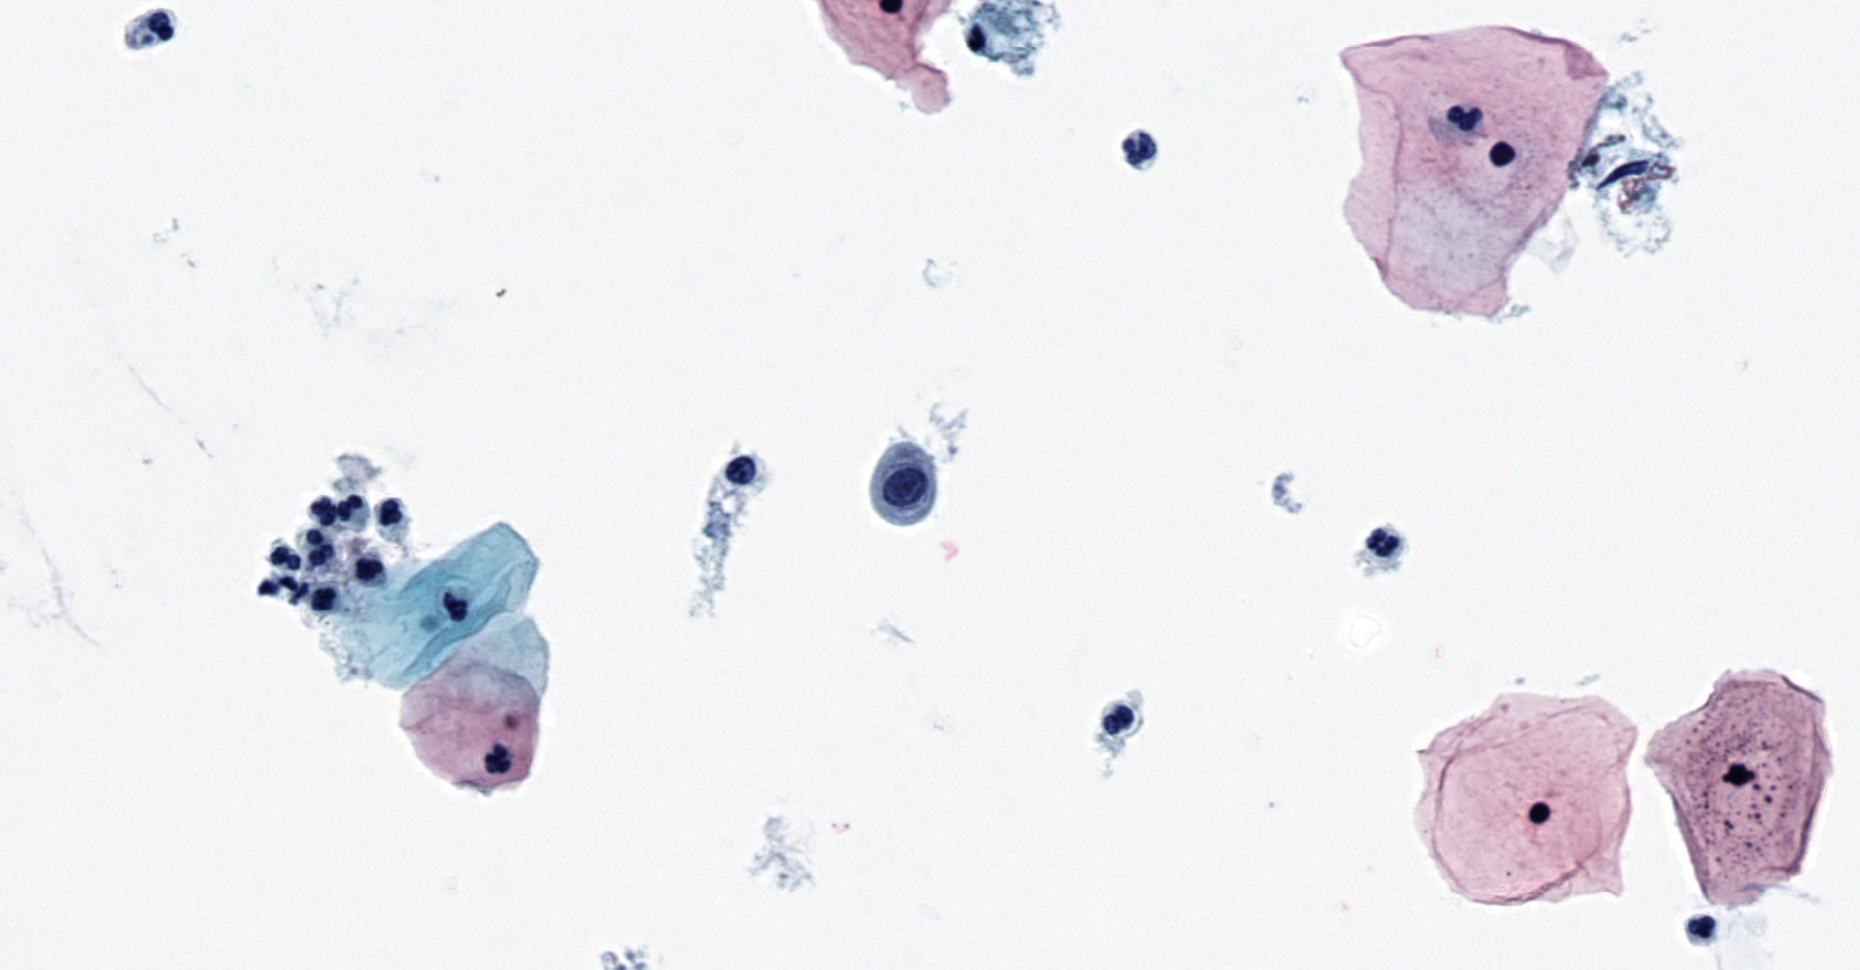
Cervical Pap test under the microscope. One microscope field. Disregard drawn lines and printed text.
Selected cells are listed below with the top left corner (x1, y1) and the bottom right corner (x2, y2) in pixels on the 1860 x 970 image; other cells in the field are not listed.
Polymorphonuclear neutrophil(s) at x1=233, y1=442, x2=424, y2=635
Polymorphonuclear neutrophil(s) at x1=994, y1=628, x2=1224, y2=801
Polymorphonuclear neutrophil(s) at x1=1066, y1=82, x2=1206, y2=189
Superficial squamous cell(s) at x1=1289, y1=1, x2=1737, y2=377
Polymorphonuclear neutrophil(s) at x1=1329, y1=490, x2=1484, y2=654
Superficial squamous cell(s) at x1=1386, y1=639, x2=1851, y2=930
Polymorphonuclear neutrophil(s) at x1=1670, y1=895, x2=1755, y2=960